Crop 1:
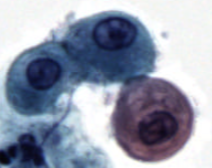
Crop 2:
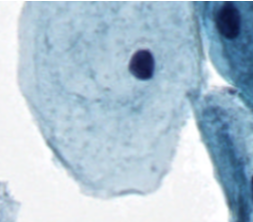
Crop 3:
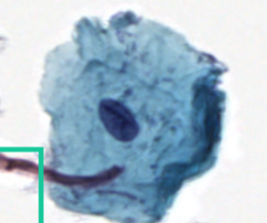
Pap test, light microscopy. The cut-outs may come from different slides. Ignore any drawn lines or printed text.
Crop 1: parabasal cell(s)
Crop 2: superficial squamous cell(s)
Crop 3: intermediate squamous cell(s)